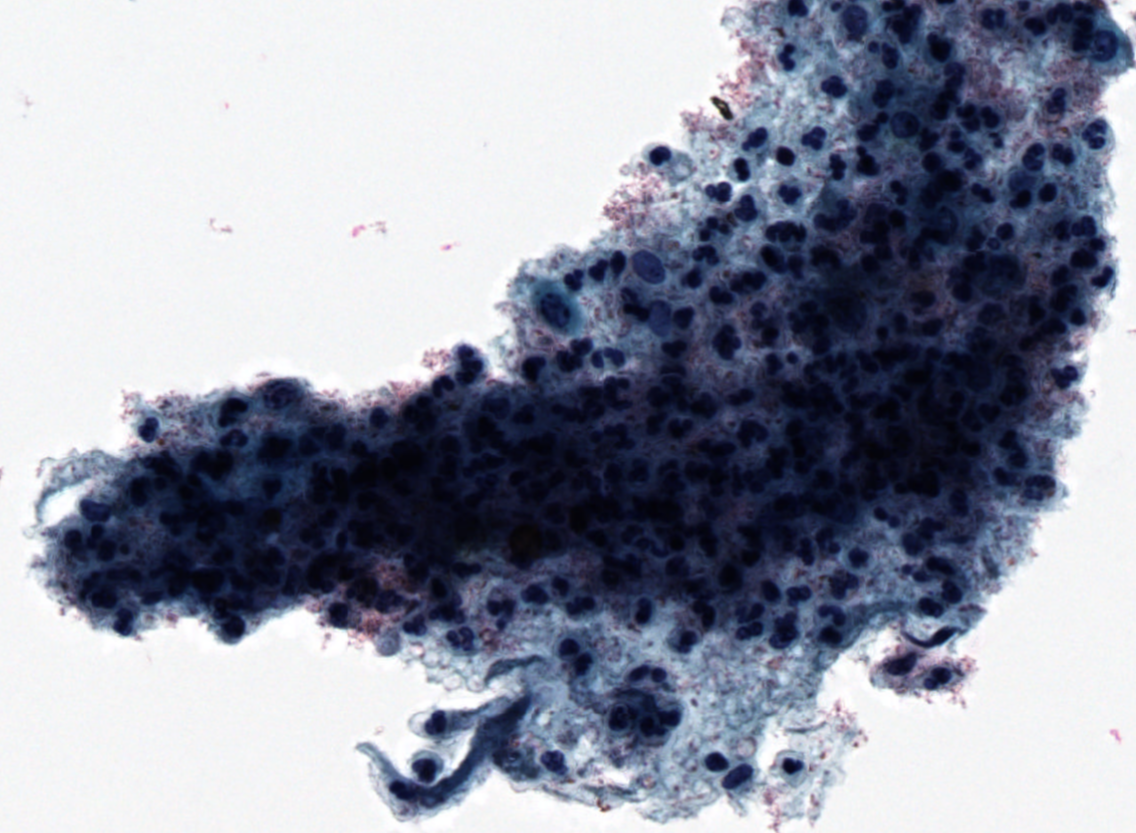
Pap test, light microscopy.
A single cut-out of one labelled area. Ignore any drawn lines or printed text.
Finding: neutrophil(s)